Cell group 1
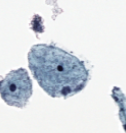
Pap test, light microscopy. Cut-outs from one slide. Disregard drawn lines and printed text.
This shows superficial squamous cell(s).
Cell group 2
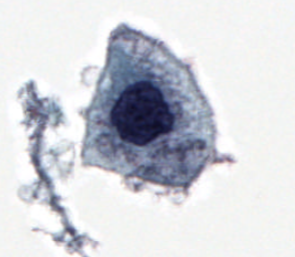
This shows ASC-H.
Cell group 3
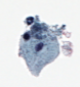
Read as superficial squamous cell(s).
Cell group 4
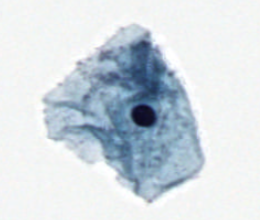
Superficial squamous cell(s).
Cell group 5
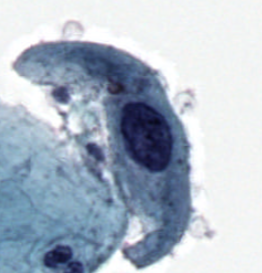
Interpretation: ASC-H.